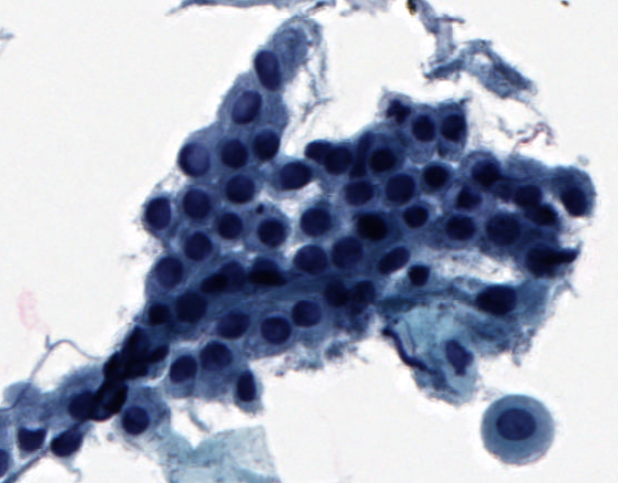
Pap test, light microscopy.
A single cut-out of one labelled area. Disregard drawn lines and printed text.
Finding: endocervical cell(s)
Category: normal cellular component